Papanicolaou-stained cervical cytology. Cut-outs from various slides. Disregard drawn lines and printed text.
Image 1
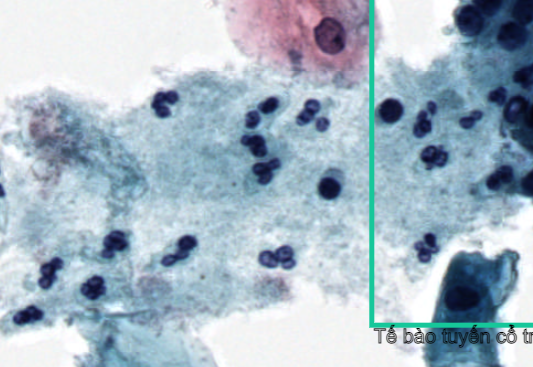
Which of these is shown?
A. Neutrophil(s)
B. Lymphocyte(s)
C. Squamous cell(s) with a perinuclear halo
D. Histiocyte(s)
A. Neutrophil(s)
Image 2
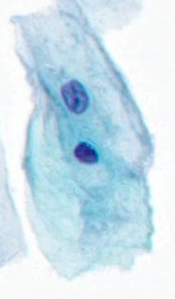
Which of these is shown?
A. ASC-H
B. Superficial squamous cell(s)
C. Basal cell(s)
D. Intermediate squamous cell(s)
D. Intermediate squamous cell(s)
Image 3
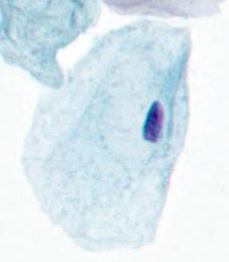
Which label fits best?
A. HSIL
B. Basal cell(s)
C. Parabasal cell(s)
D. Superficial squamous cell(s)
D. Superficial squamous cell(s)